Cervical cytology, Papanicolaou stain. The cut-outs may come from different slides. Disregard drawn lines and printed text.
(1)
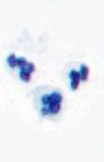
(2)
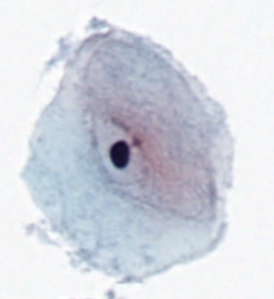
Image 1: polymorphonuclear neutrophil(s)
Image 2: superficial squamous cell(s)